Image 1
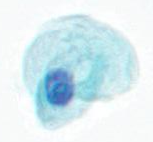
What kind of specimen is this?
Cervical Pap test under the microscope.
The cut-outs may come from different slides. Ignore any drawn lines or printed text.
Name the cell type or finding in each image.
Read as intermediate squamous cell(s).
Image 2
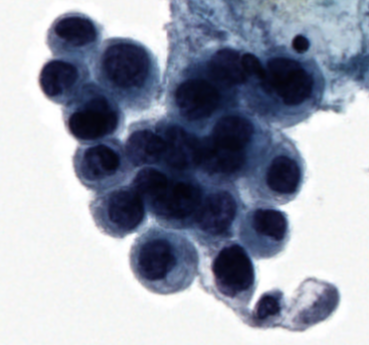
Endocervical glandular cell(s). Category: normal cellular component.
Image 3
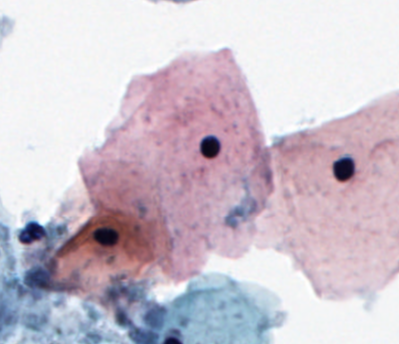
Read as shift in flora suggestive of bacterial vaginosis.
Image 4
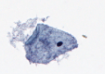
Shift in flora suggestive of bacterial vaginosis.
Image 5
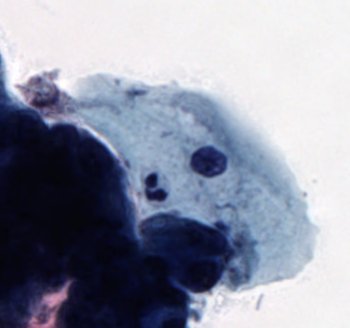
The finding here is intermediate squamous cell(s).
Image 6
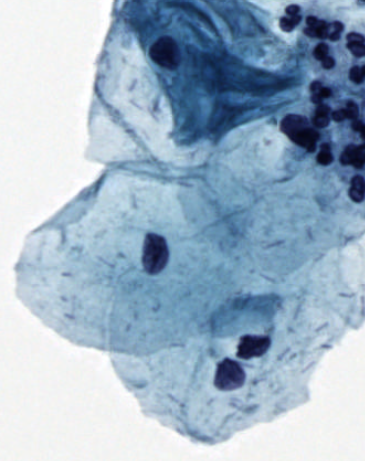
Intermediate squamous cell(s). Category: normal cellular component.